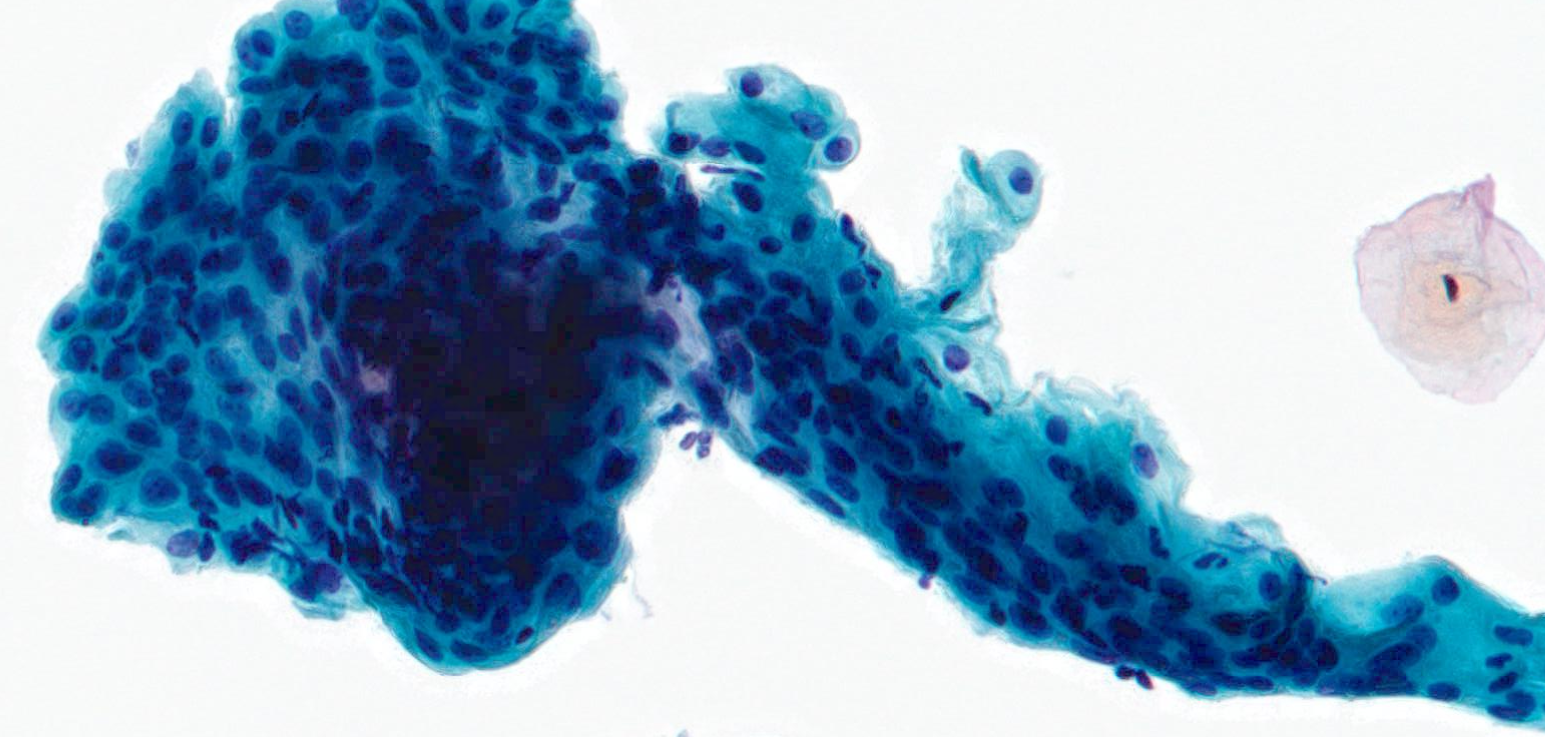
Cervical Pap test under the microscope.
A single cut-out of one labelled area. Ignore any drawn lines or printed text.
This shows squamous metaplasia.